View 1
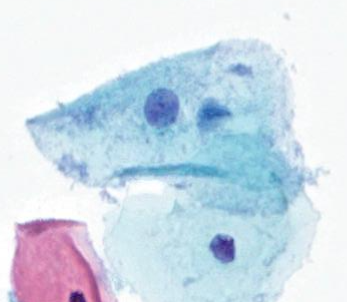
Pap test, light microscopy.
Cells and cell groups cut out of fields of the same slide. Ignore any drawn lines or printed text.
The finding here is intermediate squamous cell(s).
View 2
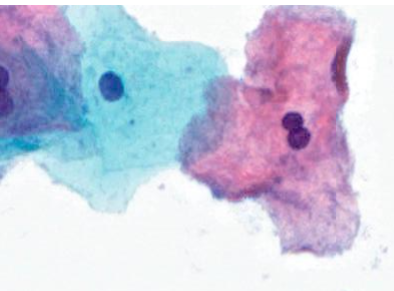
Seen here: superficial squamous cell(s) (category: normal cellular component).
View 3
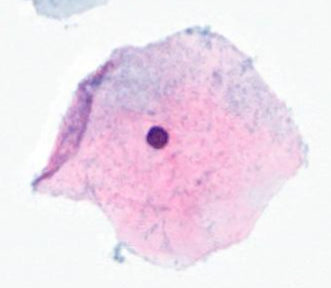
Read as superficial squamous cell(s).
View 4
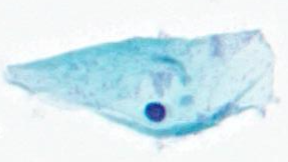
Read as superficial squamous cell(s).
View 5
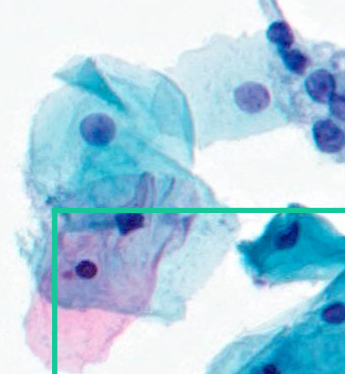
Read as intermediate squamous cell(s).
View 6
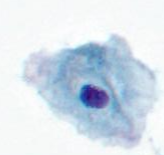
Read as superficial squamous cell(s).
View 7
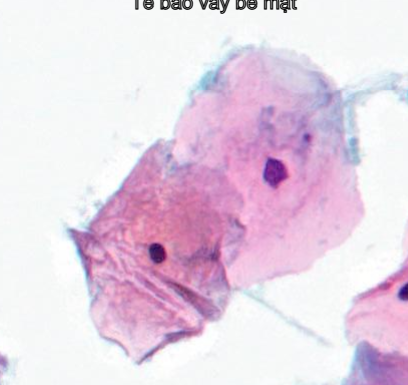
Superficial squamous cell(s).
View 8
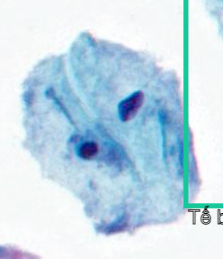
Interpretation: Gardnerella vaginalis (shift in flora suggestive of bacterial vaginosis).